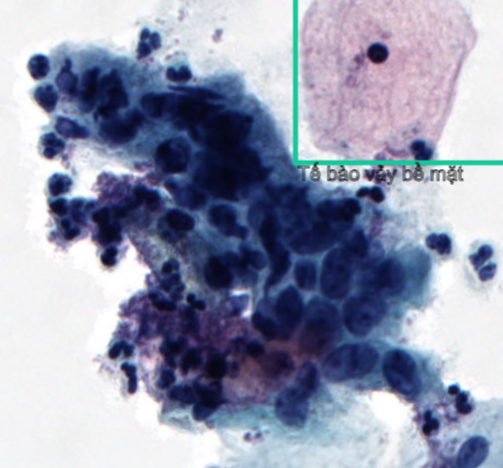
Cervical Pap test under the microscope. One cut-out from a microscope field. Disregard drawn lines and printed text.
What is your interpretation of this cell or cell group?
The finding here is endocervical glandular cell(s).